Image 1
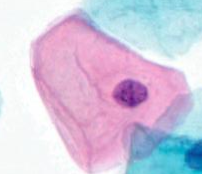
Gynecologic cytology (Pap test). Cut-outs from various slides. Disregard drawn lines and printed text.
Superficial squamous cell(s). Category: normal cellular component.
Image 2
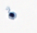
Polymorphonuclear neutrophil(s).
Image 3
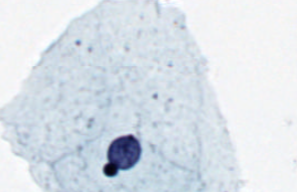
This shows intermediate squamous cell(s).
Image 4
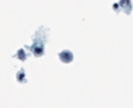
Interpretation: Trichomonas vaginalis.
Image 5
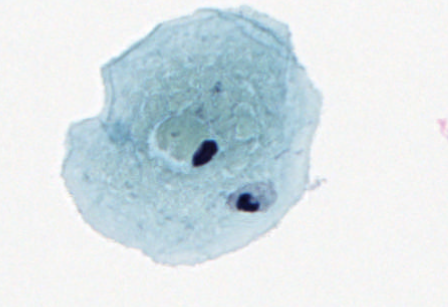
The finding here is superficial squamous cell(s).
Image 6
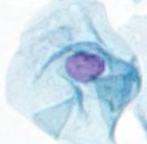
Intermediate squamous cell(s). Category: normal cellular component.
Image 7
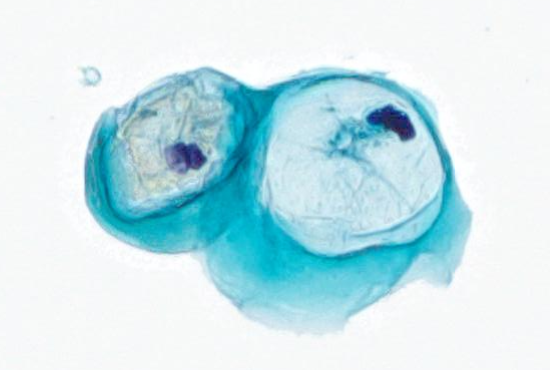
Atypical squamous cells of undetermined significance (ASC-US).
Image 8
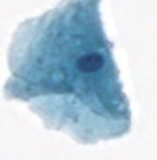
The finding here is superficial squamous cell(s).